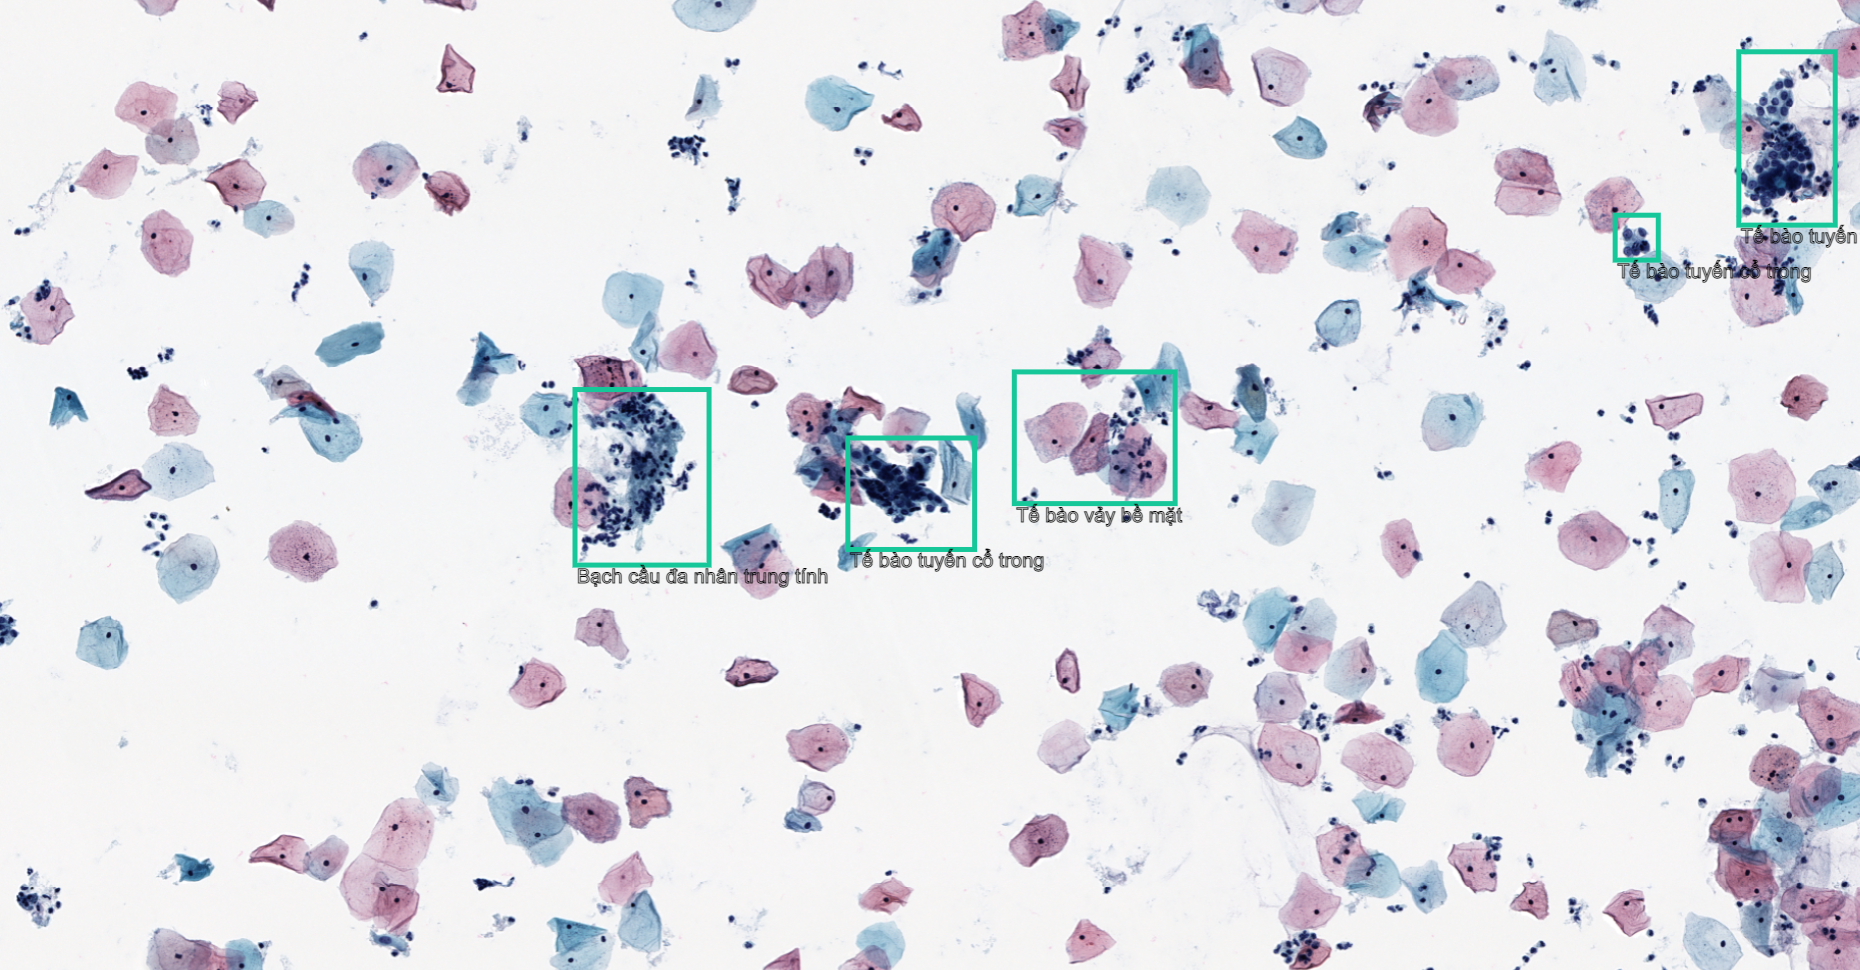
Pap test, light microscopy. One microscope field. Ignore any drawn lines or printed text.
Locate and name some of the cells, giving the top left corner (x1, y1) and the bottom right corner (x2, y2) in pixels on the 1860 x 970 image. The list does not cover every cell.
- x1=232, y1=481, x2=350, y2=596: superficial squamous cell(s)
- x1=247, y1=764, x2=452, y2=945: superficial squamous cell(s)
- x1=267, y1=240, x2=345, y2=332: neutrophil(s)
- x1=468, y1=742, x2=710, y2=969: superficial squamous cell(s)
- x1=575, y1=390, x2=709, y2=565: neutrophil(s)
- x1=709, y1=641, x2=865, y2=809: superficial squamous cell(s)
- x1=734, y1=209, x2=870, y2=348: superficial squamous cell(s)
- x1=845, y1=132, x2=926, y2=174: neutrophil(s)
- x1=994, y1=768, x2=1118, y2=897: superficial squamous cell(s)
- x1=1014, y1=372, x2=1175, y2=504: superficial squamous cell(s)
- x1=1130, y1=18, x2=1383, y2=191: superficial squamous cell(s)
- x1=1362, y1=501, x2=1535, y2=715: superficial squamous cell(s)
- x1=1404, y1=307, x2=1436, y2=348: neutrophil(s)
- x1=1615, y1=215, x2=1658, y2=260: endocervical glandular cell(s)
- x1=1729, y1=377, x2=1860, y2=611: superficial squamous cell(s)
- x1=1739, y1=52, x2=1835, y2=225: endocervical glandular cell(s)